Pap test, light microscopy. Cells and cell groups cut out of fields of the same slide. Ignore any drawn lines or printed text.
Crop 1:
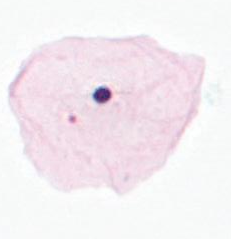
Read as superficial squamous cell(s).
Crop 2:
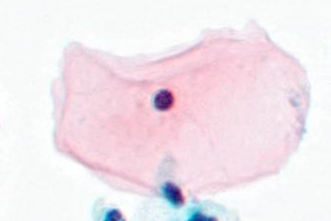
Interpretation: superficial squamous cell(s).
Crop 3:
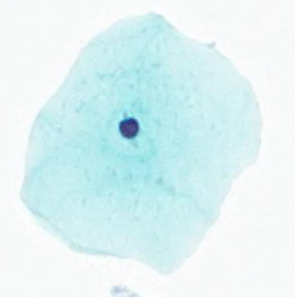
Superficial squamous cell(s).
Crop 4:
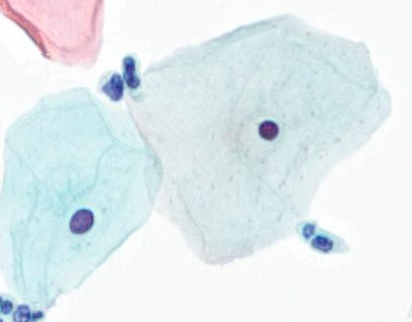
Seen here: superficial squamous cell(s) (category: normal cellular component).
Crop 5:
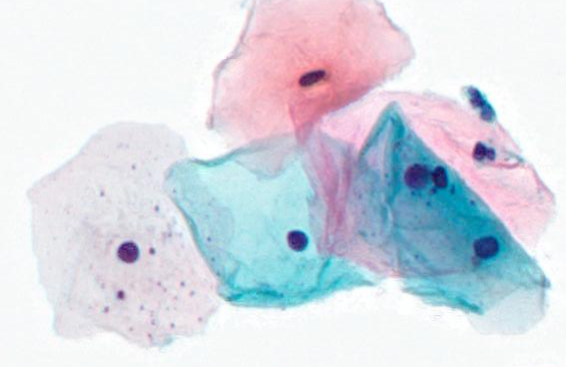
Interpretation: superficial squamous cell(s).